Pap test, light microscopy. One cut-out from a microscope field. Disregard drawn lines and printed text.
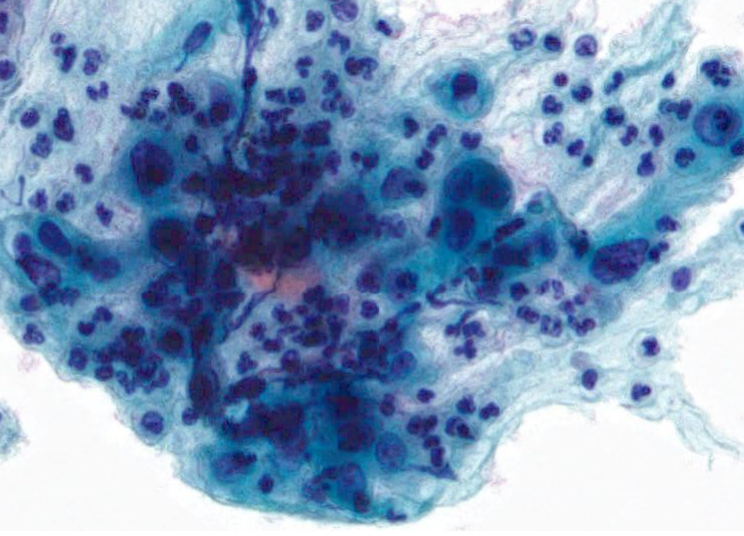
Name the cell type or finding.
Squamous cell carcinoma (SCC). Category: epithelial cell abnormality, squamous.